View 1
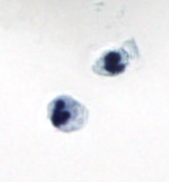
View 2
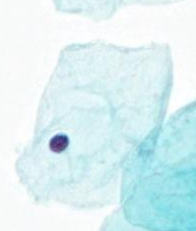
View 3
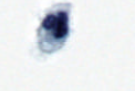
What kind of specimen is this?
Pap test, light microscopy.
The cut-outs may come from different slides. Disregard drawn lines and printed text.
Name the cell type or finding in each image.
View 1: neutrophil(s)
View 2: superficial squamous cell(s)
View 3: neutrophil(s)